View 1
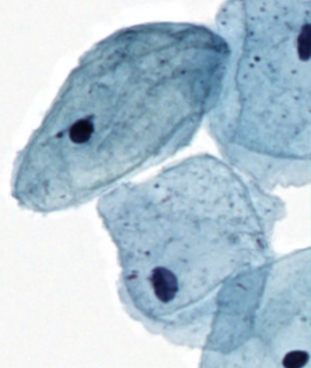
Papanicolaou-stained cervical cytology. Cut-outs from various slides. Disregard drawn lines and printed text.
This shows intermediate squamous cell(s).
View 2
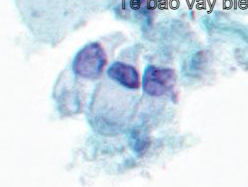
This shows endocervical glandular cell(s).
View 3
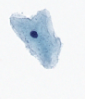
Interpretation: intermediate squamous cell(s).
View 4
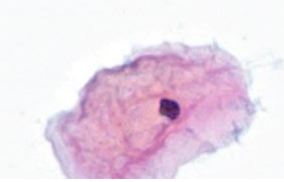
Interpretation: superficial squamous cell(s).
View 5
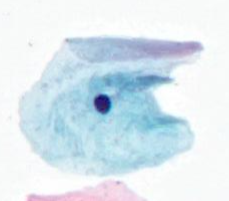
The finding here is superficial squamous cell(s).